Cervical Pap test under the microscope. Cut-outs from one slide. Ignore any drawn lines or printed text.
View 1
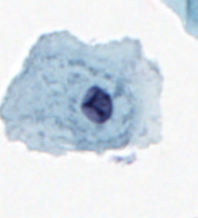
Finding: intermediate squamous cell(s)
Category: normal cellular component
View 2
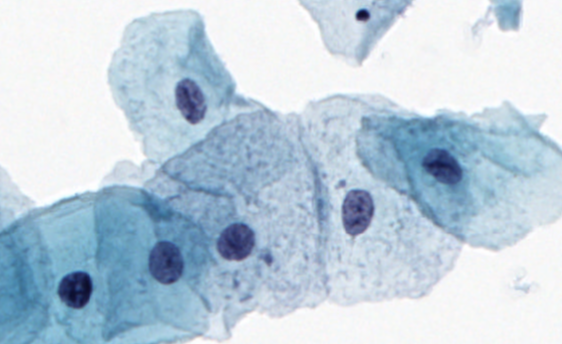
Finding: intermediate squamous cell(s)
Category: normal cellular component
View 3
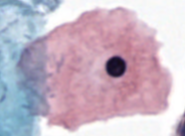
Finding: superficial squamous cell(s)
Category: normal cellular component
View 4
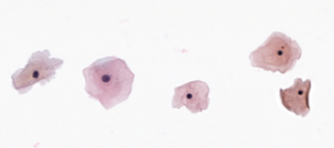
Finding: superficial squamous cell(s)
Category: normal cellular component
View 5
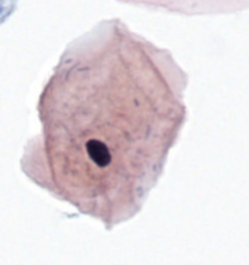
Finding: superficial squamous cell(s)
Category: normal cellular component